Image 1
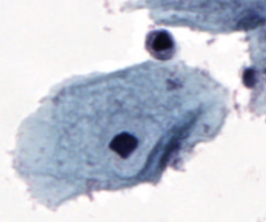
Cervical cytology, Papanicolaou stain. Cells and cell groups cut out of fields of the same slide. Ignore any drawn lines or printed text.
Read as superficial squamous cell(s).
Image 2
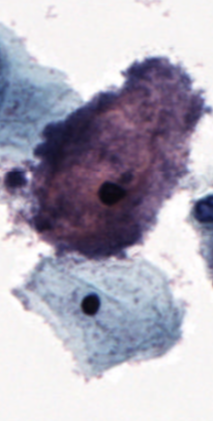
Superficial squamous cell(s).
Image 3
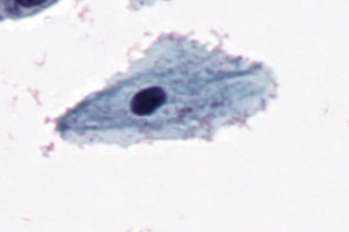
Read as superficial squamous cell(s).
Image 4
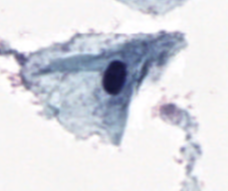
Superficial squamous cell(s).
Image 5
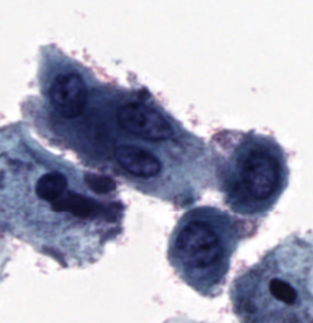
Read as squamous metaplasia.
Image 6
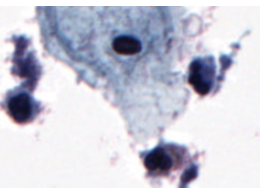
Seen here: superficial squamous cell(s) (category: normal cellular component).